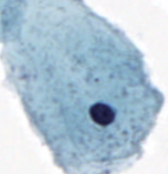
Gynecologic cytology (Pap test).
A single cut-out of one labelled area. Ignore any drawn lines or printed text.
This shows superficial squamous cell(s).